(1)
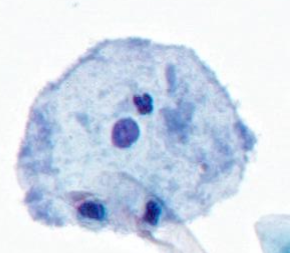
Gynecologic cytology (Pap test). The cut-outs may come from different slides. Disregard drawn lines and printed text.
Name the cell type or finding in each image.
The finding here is Gardnerella vaginalis.
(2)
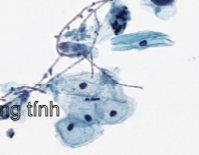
Read as fungal organisms morphologically consistent with Candida spp.
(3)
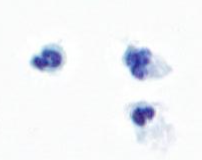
Polymorphonuclear neutrophil(s).
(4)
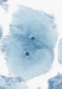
Seen here: superficial squamous cell(s) (category: normal cellular component).
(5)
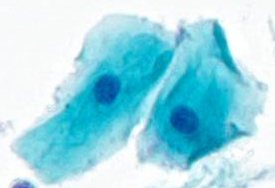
Seen here: intermediate squamous cell(s) (category: normal cellular component).
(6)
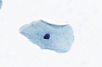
The finding here is intermediate squamous cell(s).
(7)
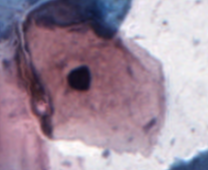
The finding here is superficial squamous cell(s).
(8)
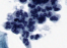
The finding here is polymorphonuclear neutrophil(s).